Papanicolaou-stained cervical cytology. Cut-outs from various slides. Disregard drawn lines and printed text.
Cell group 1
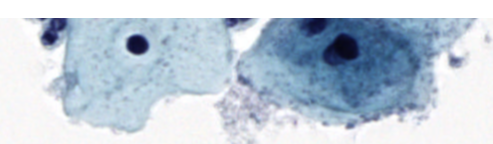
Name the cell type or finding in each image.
Read as intermediate squamous cell(s).
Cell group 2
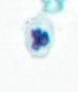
The finding here is polymorphonuclear neutrophil(s).